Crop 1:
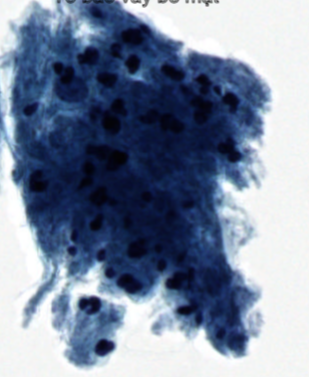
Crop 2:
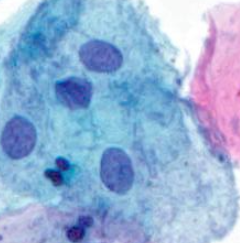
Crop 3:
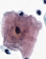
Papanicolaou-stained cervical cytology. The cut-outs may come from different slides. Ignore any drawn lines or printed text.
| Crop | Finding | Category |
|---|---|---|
| 1 | polymorphonuclear neutrophil(s) | - |
| 2 | Gardnerella vaginalis (shift in flora suggestive of bacterial vaginosis) | organism |
| 3 | superficial squamous cell(s) | normal cellular component |